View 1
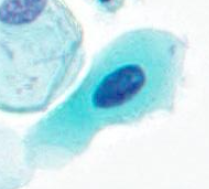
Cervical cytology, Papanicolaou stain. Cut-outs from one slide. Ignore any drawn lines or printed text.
This shows squamous metaplasia.
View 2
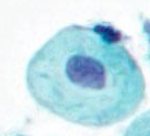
Read as squamous metaplasia.
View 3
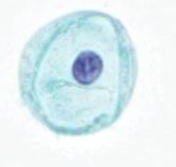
This shows squamous cell(s) with a perinuclear halo.
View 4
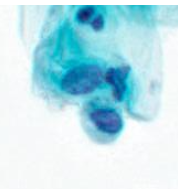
Read as squamous metaplasia.
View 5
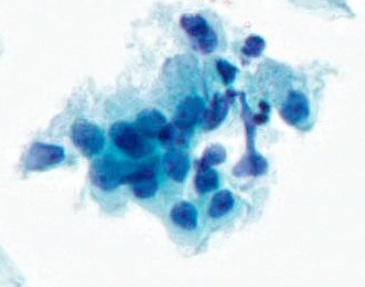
The finding here is endocervical cell(s).